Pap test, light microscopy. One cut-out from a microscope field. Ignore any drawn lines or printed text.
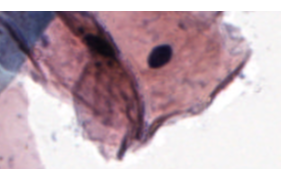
Seen here: superficial squamous cell(s) (category: normal cellular component).